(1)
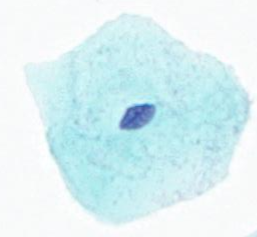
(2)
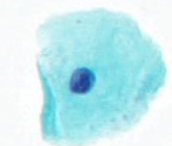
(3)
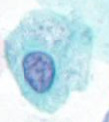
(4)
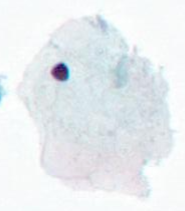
Pap test, light microscopy.
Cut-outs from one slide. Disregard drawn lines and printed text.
Image 1: intermediate squamous cell(s)
Image 2: intermediate squamous cell(s)
Image 3: parabasal cell(s)
Image 4: superficial squamous cell(s)